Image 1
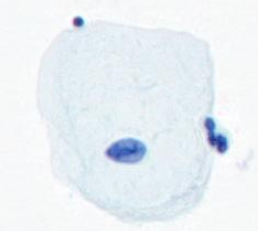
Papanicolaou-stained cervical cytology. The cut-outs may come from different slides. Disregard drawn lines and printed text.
{"finding": "intermediate squamous cell(s)", "category": "normal cellular component"}
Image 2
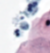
{"finding": "Trichomonas vaginalis", "category": "organism"}
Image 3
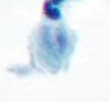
{"finding": "Trichomonas vaginalis", "category": "organism"}